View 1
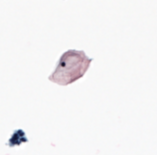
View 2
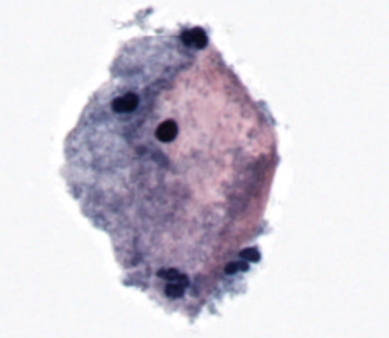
Gynecologic cytology (Pap test).
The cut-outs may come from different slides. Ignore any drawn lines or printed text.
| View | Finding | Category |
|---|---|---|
| 1 | superficial squamous cell(s) | normal cellular component |
| 2 | Gardnerella vaginalis | organism |